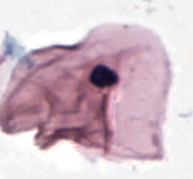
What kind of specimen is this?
Gynecologic cytology (Pap test).
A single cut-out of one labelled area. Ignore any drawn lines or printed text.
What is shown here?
Superficial squamous cell(s).